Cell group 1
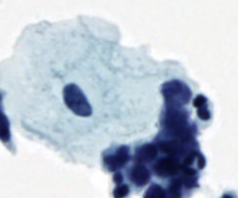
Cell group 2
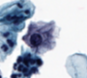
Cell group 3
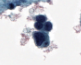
Papanicolaou-stained cervical cytology.
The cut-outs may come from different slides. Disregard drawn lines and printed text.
{"cell_group_1": "intermediate squamous cell(s)", "cell_group_2": "LSIL", "cell_group_3": "atypical glandular cells, NOS"}